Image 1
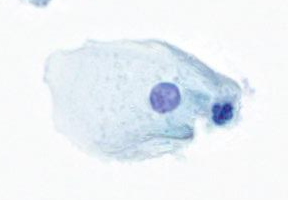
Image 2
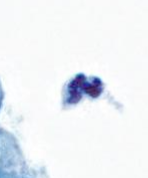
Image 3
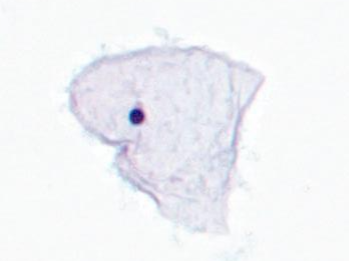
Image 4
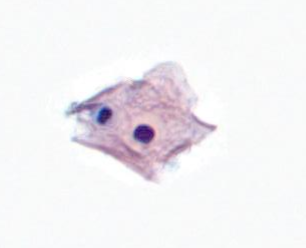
Cervical cytology, Papanicolaou stain.
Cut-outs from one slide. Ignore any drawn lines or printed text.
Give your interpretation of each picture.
Image 1: intermediate squamous cell(s)
Image 2: neutrophil(s)
Image 3: superficial squamous cell(s)
Image 4: superficial squamous cell(s)